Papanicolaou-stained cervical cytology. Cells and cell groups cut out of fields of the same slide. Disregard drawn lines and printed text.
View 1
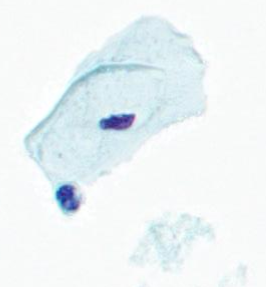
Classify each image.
The finding here is superficial squamous cell(s).
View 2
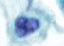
The finding here is polymorphonuclear neutrophil(s).
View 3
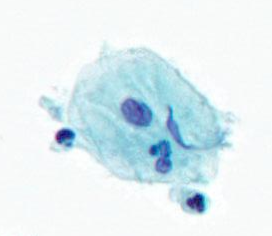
Interpretation: intermediate squamous cell(s).
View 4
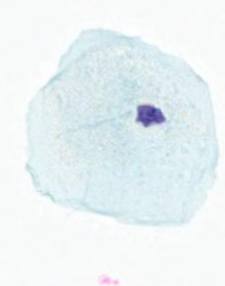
Seen here: superficial squamous cell(s) (category: normal cellular component).
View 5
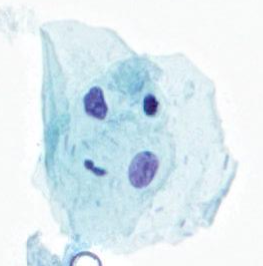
The finding here is intermediate squamous cell(s).
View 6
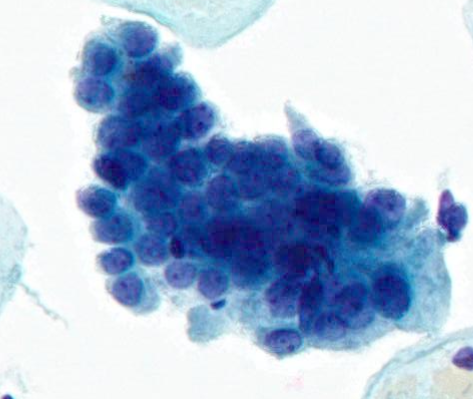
Interpretation: atypical glandular cells, favor neoplastic.
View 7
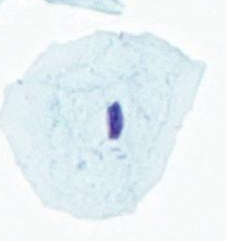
Superficial squamous cell(s). Category: normal cellular component.
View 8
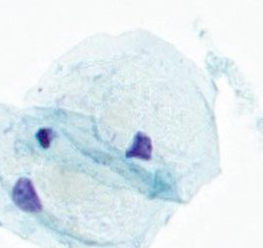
Read as superficial squamous cell(s).